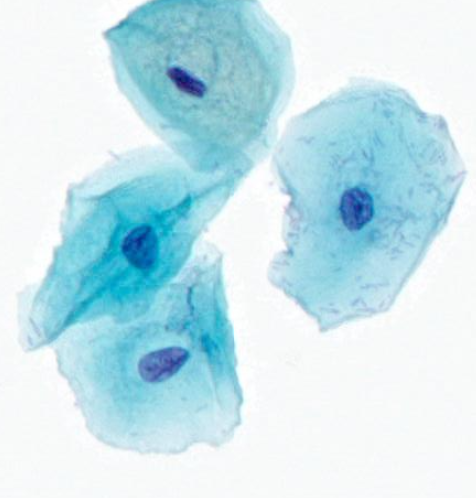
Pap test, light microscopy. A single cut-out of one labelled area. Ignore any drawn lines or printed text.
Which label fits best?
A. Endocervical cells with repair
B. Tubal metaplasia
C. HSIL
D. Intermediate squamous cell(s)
D. Intermediate squamous cell(s)